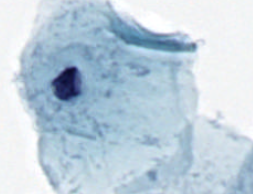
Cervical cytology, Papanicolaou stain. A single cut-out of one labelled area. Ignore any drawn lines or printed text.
The finding here is superficial squamous cell(s).